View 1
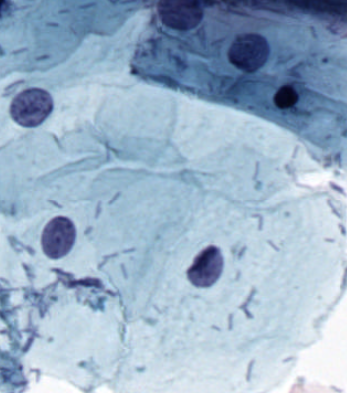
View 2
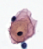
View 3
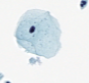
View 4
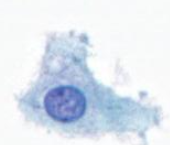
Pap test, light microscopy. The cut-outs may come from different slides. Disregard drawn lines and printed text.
View 1: intermediate squamous cell(s)
View 2: superficial squamous cell(s)
View 3: intermediate squamous cell(s)
View 4: ASC-US